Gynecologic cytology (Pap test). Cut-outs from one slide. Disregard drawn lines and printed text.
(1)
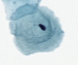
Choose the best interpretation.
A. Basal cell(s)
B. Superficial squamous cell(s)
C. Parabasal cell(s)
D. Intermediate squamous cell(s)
B. Superficial squamous cell(s)
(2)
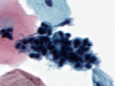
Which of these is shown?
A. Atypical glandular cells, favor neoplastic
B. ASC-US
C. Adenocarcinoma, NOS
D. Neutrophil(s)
D. Neutrophil(s)